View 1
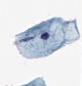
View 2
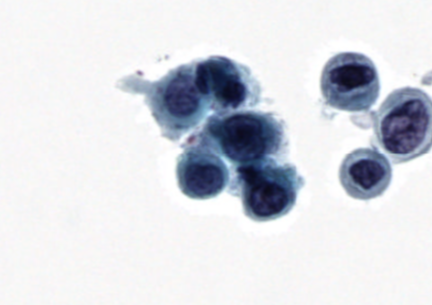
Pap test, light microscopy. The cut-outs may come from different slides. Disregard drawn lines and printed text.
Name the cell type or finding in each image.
View 1: intermediate squamous cell(s)
View 2: HSIL